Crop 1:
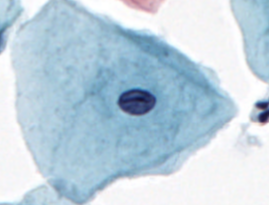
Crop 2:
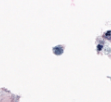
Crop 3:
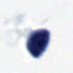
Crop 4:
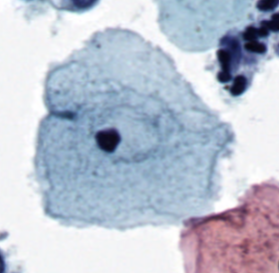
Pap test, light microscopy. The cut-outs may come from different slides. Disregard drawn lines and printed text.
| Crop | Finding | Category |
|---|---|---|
| 1 | intermediate squamous cell(s) | normal cellular component |
| 2 | Trichomonas vaginalis | organism |
| 3 | lymphocyte(s) | - |
| 4 | superficial squamous cell(s) | normal cellular component |